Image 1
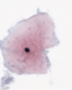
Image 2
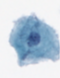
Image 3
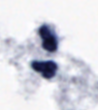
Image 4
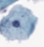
Gynecologic cytology (Pap test).
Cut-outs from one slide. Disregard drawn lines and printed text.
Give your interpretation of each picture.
Image 1: superficial squamous cell(s)
Image 2: intermediate squamous cell(s)
Image 3: neutrophil(s)
Image 4: intermediate squamous cell(s)